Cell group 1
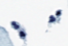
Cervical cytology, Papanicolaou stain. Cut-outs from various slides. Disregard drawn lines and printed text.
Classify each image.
This shows neutrophil(s).
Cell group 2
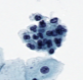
Neutrophil(s).
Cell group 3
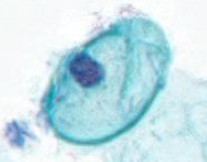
Seen here: squamous metaplasia (category: non-neoplastic finding).
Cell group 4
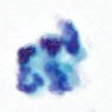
Read as neutrophil(s).
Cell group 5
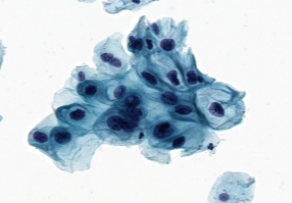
Seen here: LSIL (category: epithelial cell abnormality, squamous).